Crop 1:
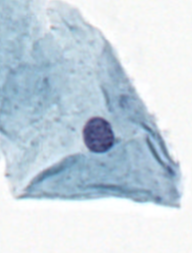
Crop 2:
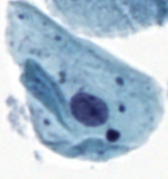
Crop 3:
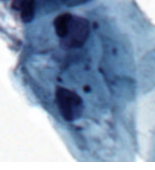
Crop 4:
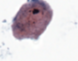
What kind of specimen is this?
Cervical cytology, Papanicolaou stain.
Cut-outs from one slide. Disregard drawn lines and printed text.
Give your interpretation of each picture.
Crop 1: intermediate squamous cell(s)
Crop 2: intermediate squamous cell(s)
Crop 3: intermediate squamous cell(s)
Crop 4: superficial squamous cell(s)